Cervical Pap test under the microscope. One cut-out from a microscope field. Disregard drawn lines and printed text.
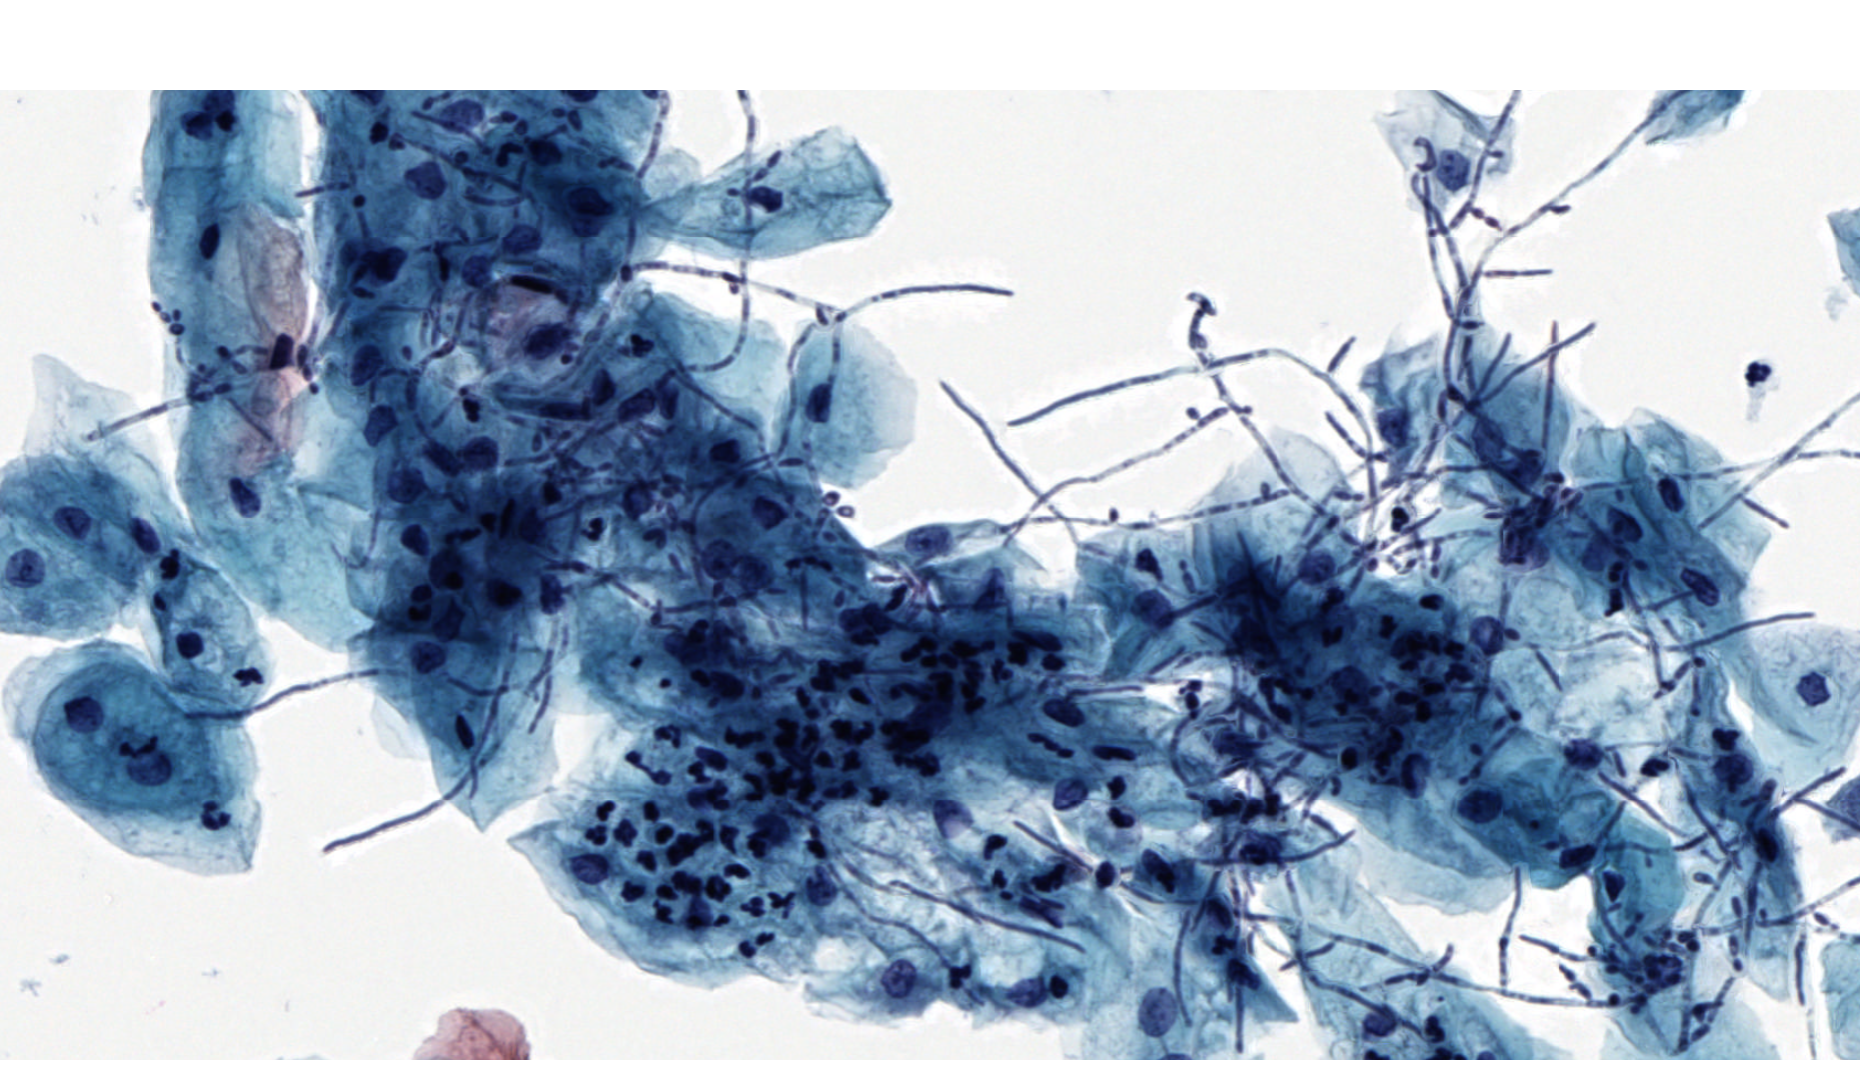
Finding: fungal organisms morphologically consistent with Candida spp.
Category: organism